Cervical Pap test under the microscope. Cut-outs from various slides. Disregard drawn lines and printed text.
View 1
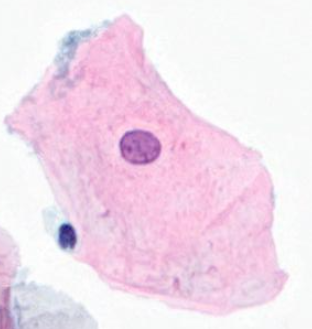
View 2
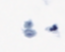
View 1: intermediate squamous cell(s)
View 2: Trichomonas vaginalis